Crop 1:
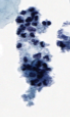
Papanicolaou-stained cervical cytology.
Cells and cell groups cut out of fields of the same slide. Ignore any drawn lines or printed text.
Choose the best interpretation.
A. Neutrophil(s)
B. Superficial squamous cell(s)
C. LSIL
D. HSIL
A. Neutrophil(s)
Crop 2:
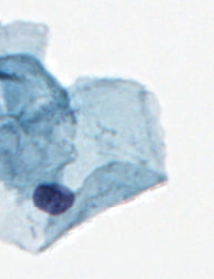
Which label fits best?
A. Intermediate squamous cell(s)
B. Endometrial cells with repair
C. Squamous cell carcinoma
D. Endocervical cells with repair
A. Intermediate squamous cell(s)